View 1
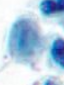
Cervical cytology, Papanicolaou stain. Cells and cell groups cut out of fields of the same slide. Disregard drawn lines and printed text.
This shows Trichomonas vaginalis.
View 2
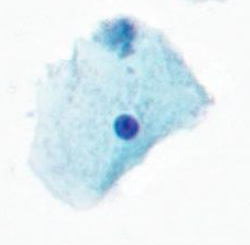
Seen here: superficial squamous cell(s) (category: normal cellular component).
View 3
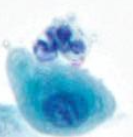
Interpretation: squamous metaplasia.
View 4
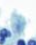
Seen here: Trichomonas vaginalis (category: organism).
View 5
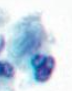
This shows Trichomonas vaginalis.